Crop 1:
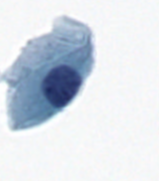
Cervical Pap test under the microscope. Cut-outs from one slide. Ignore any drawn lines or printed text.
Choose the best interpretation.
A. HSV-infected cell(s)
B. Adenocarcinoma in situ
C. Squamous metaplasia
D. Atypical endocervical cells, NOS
C. Squamous metaplasia
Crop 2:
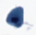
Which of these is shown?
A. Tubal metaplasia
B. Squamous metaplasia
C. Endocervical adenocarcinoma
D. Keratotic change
B. Squamous metaplasia
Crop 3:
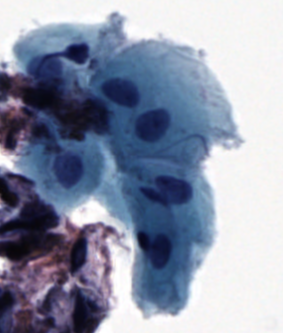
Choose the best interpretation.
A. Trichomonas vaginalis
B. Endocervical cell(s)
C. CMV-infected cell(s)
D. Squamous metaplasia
D. Squamous metaplasia